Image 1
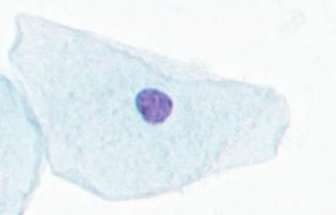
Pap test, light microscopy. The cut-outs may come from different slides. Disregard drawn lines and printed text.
Intermediate squamous cell(s). Category: normal cellular component.
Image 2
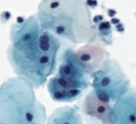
Seen here: intermediate squamous cell(s) (category: normal cellular component).
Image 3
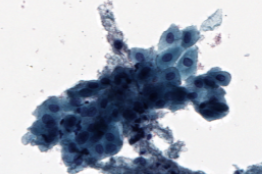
Interpretation: squamous metaplasia.
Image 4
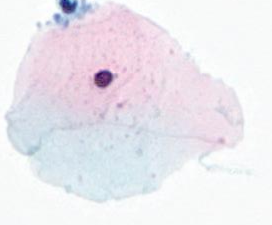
Read as superficial squamous cell(s).
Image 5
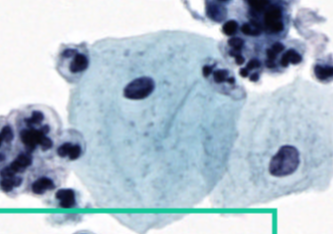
Intermediate squamous cell(s).
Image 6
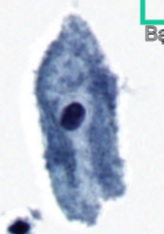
Seen here: shift in flora suggestive of bacterial vaginosis (category: organism).